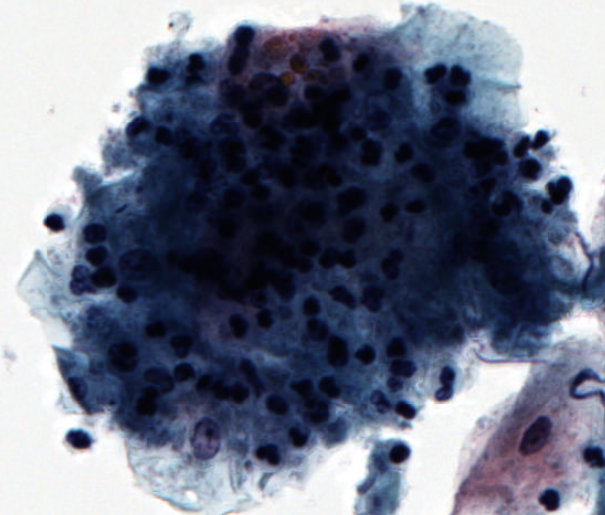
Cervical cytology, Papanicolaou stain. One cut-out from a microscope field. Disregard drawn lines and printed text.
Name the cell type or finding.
Interpretation: neutrophil(s).